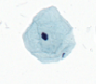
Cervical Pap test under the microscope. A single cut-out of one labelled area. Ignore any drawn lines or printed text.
Superficial squamous cell(s).